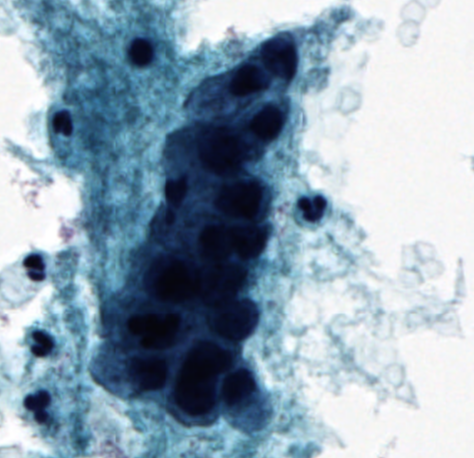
Pap test, light microscopy.
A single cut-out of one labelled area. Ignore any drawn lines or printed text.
Seen here: endocervical cell(s) (category: normal cellular component).